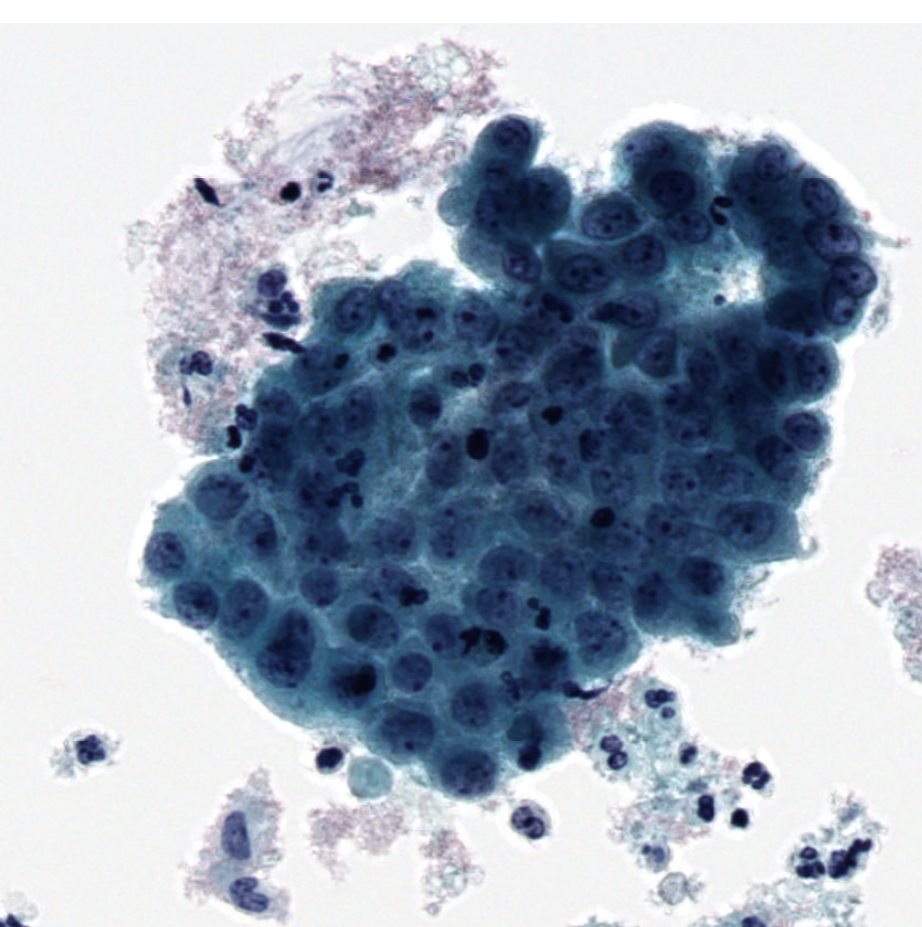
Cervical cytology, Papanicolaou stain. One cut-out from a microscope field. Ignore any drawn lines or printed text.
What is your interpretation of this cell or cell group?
Interpretation: endocervical glandular cell(s).